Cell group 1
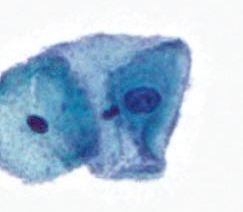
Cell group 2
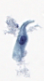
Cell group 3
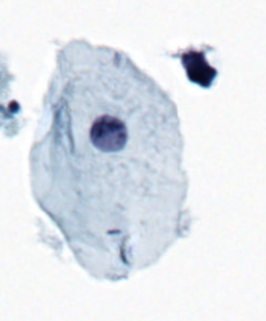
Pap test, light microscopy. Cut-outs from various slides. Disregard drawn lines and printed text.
Cell group 1: shift in flora suggestive of bacterial vaginosis
Cell group 2: intermediate squamous cell(s)
Cell group 3: intermediate squamous cell(s)